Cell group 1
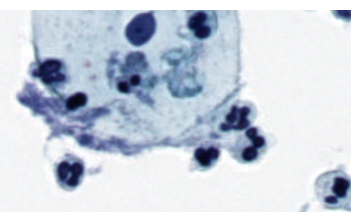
Papanicolaou-stained cervical cytology.
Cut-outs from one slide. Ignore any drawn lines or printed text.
Interpretation: intermediate squamous cell(s).
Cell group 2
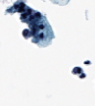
The finding here is neutrophil(s).
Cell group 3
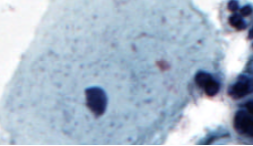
This shows superficial squamous cell(s).